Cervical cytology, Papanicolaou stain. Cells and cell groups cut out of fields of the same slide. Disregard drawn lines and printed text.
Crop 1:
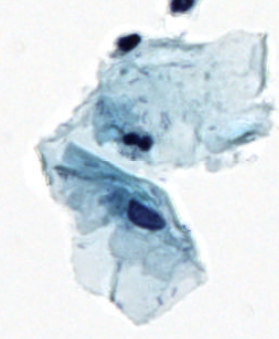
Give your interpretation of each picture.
Intermediate squamous cell(s). Category: normal cellular component.
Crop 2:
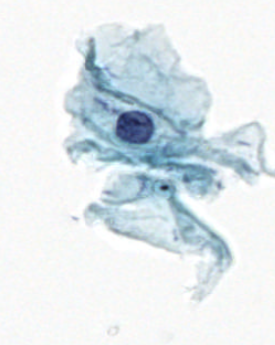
This shows intermediate squamous cell(s).
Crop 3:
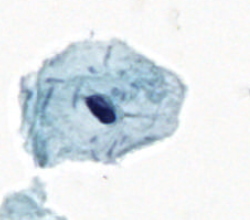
Interpretation: intermediate squamous cell(s).
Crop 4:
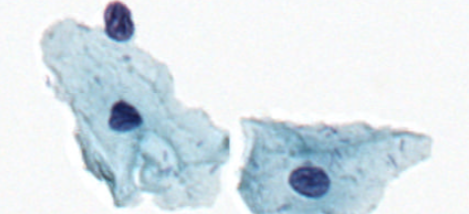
Intermediate squamous cell(s). Category: normal cellular component.